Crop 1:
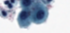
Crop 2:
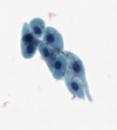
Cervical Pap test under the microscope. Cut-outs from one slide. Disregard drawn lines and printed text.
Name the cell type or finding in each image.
Crop 1: parabasal cell(s)
Crop 2: parabasal cell(s)